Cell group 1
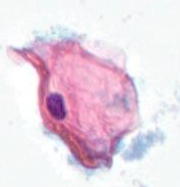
Papanicolaou-stained cervical cytology.
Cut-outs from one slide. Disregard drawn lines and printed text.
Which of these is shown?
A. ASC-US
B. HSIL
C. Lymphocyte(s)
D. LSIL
A. ASC-US
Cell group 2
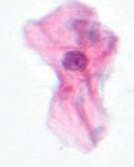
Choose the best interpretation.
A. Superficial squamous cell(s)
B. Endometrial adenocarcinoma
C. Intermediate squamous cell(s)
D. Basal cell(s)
C. Intermediate squamous cell(s)